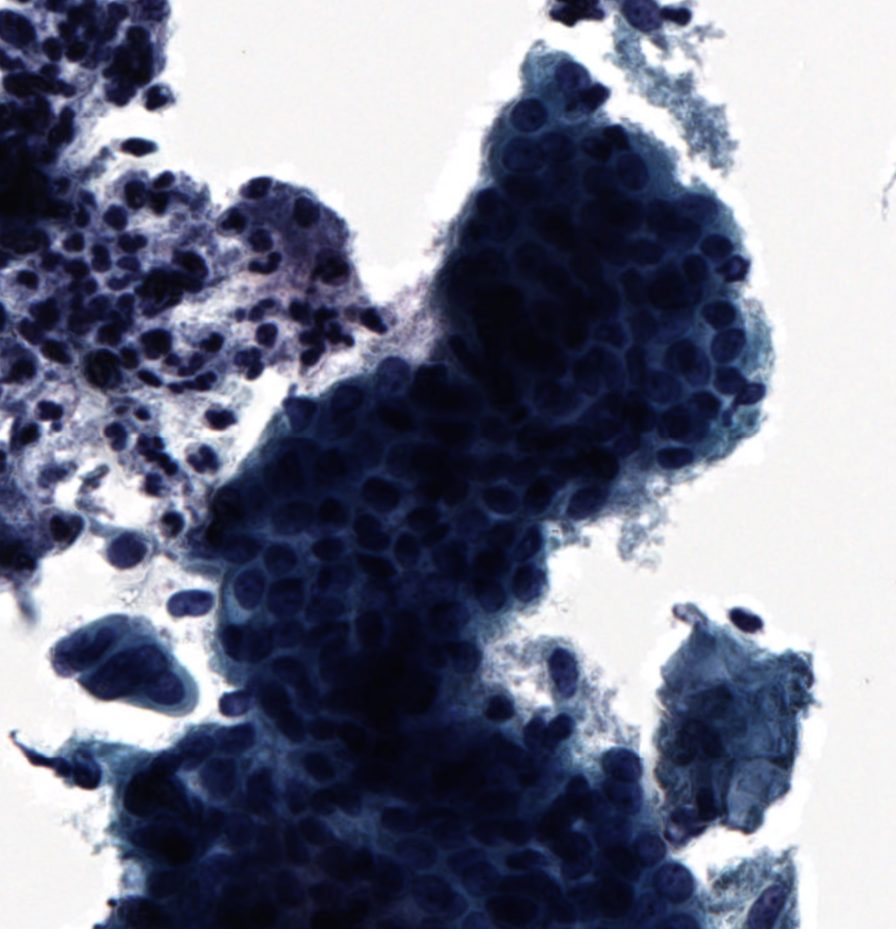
Gynecologic cytology (Pap test).
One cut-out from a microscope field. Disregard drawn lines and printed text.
{"finding": "endocervical cell(s)", "category": "normal cellular component"}